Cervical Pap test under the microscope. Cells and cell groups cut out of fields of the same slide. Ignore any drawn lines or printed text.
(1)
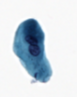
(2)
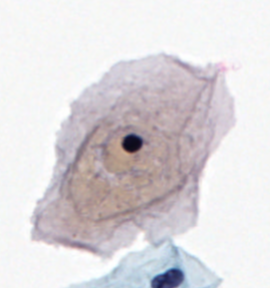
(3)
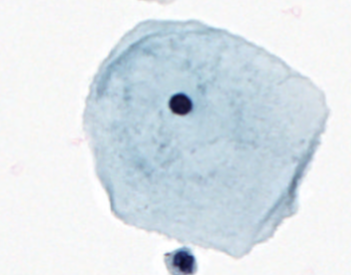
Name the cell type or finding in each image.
Image 1: LSIL
Image 2: superficial squamous cell(s)
Image 3: superficial squamous cell(s)